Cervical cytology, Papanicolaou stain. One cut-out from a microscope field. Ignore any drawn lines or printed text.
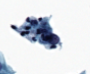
This shows polymorphonuclear neutrophil(s).